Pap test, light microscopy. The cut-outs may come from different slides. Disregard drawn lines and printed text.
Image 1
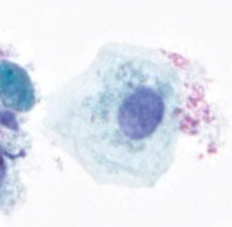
The finding here is atypical squamous cells of undetermined significance (ASC-US).
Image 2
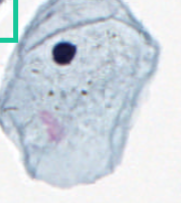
This shows superficial squamous cell(s).
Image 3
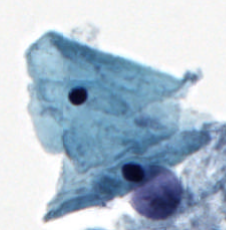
Superficial squamous cell(s). Category: normal cellular component.
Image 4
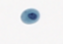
Interpretation: parabasal cell(s).
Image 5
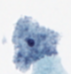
The finding here is shift in flora suggestive of bacterial vaginosis.